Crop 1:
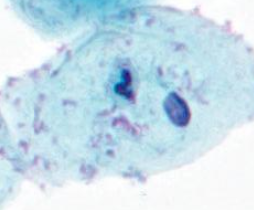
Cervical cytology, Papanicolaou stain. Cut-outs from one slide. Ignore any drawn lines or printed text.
Seen here: Gardnerella vaginalis (shift in flora suggestive of bacterial vaginosis) (category: organism).
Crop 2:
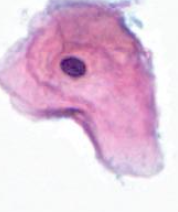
Superficial squamous cell(s).